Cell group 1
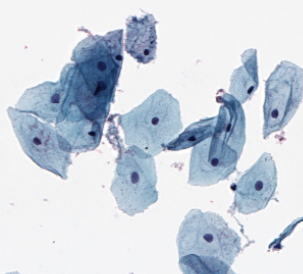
Cervical cytology, Papanicolaou stain.
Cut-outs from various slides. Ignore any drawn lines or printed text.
The finding here is intermediate squamous cell(s).
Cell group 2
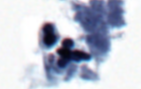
Read as polymorphonuclear neutrophil(s).
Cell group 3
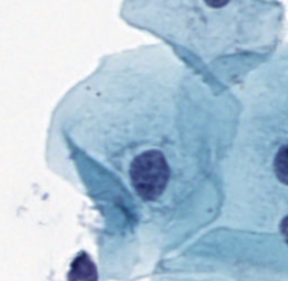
Intermediate squamous cell(s). Category: normal cellular component.
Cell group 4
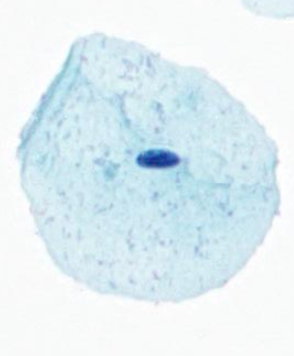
Superficial squamous cell(s). Category: normal cellular component.
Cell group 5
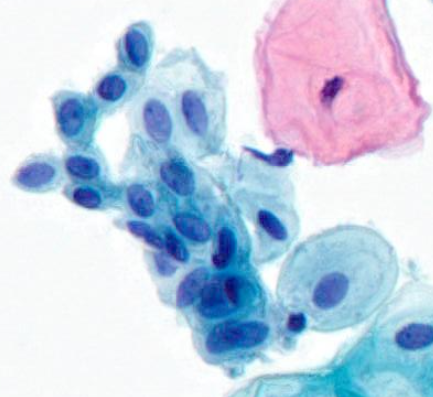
Squamous metaplasia.
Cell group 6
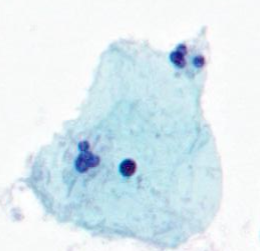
Superficial squamous cell(s).